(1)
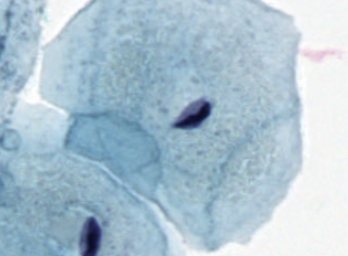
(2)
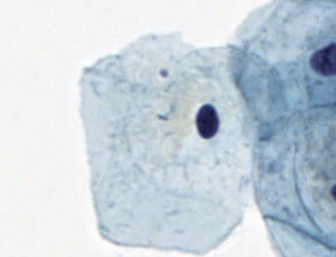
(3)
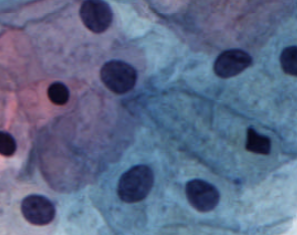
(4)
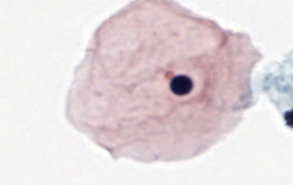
Gynecologic cytology (Pap test).
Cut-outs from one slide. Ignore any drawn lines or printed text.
Image 1: intermediate squamous cell(s)
Image 2: superficial squamous cell(s)
Image 3: intermediate squamous cell(s)
Image 4: superficial squamous cell(s)